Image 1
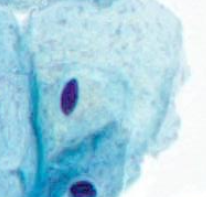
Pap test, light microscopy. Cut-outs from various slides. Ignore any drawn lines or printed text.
This shows superficial squamous cell(s).
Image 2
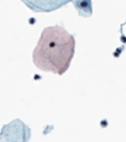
The finding here is superficial squamous cell(s).
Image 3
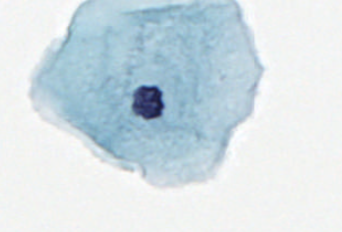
Intermediate squamous cell(s).